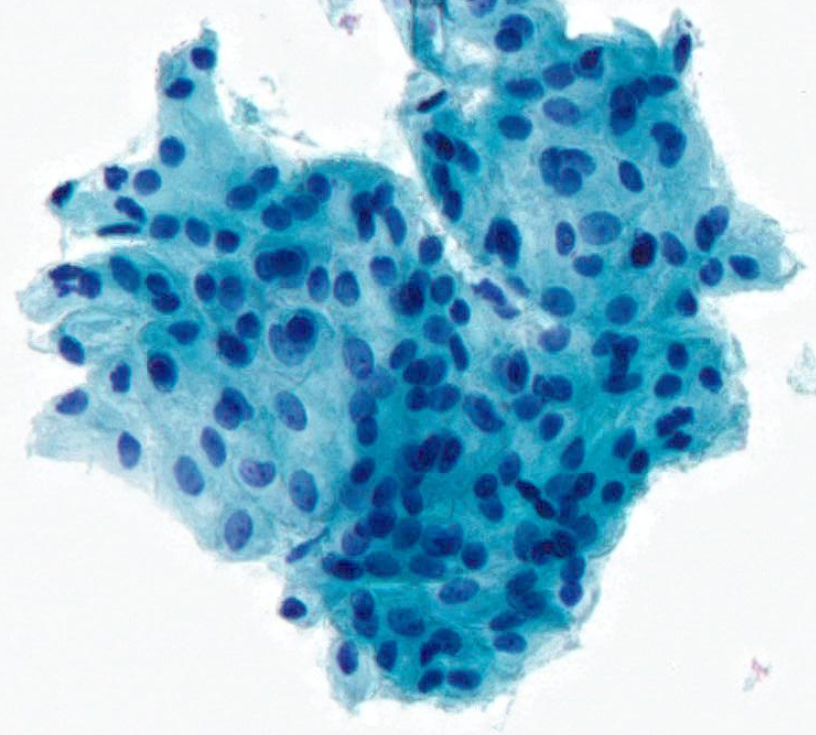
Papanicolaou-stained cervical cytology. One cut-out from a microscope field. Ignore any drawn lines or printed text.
Finding: squamous metaplasia
Category: non-neoplastic finding